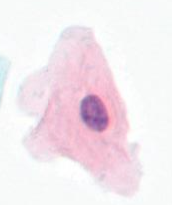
Cervical Pap test under the microscope.
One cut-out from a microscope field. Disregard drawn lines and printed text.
The finding here is intermediate squamous cell(s).